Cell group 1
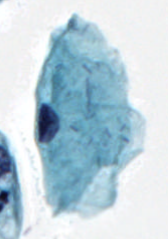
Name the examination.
Cervical Pap test under the microscope.
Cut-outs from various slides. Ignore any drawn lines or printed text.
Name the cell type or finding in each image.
This shows intermediate squamous cell(s).
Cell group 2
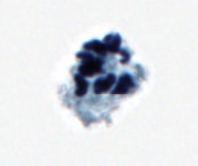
Read as polymorphonuclear neutrophil(s).
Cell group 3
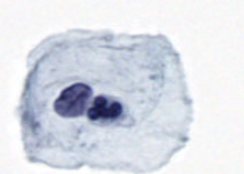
Read as intermediate squamous cell(s).
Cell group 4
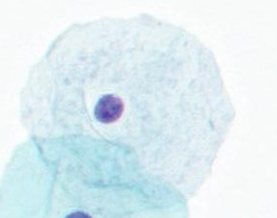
Intermediate squamous cell(s).